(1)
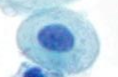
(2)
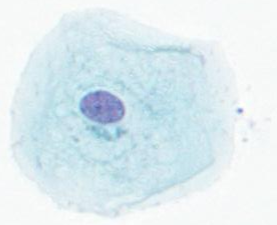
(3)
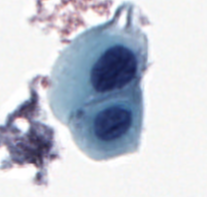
Gynecologic cytology (Pap test).
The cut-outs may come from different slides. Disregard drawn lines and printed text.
Image 1: parabasal cell(s)
Image 2: intermediate squamous cell(s)
Image 3: squamous metaplasia